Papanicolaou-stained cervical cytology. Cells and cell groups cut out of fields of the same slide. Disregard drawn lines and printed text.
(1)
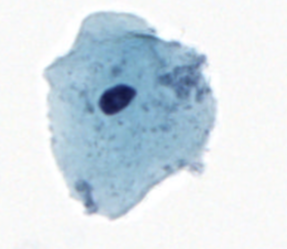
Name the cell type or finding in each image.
Interpretation: intermediate squamous cell(s).
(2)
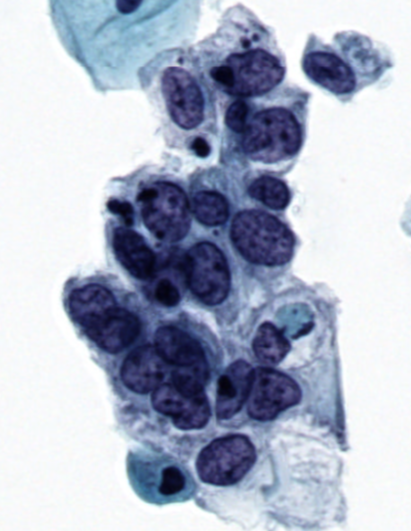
Read as HSIL.
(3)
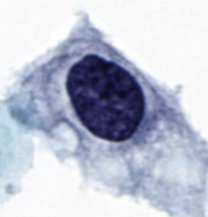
This shows HSIL.
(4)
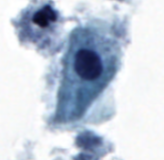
Interpretation: intermediate squamous cell(s).
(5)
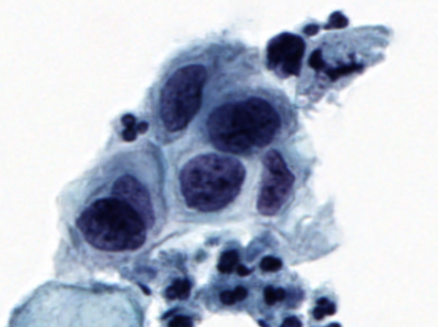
HSIL.
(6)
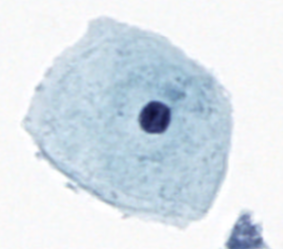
Superficial squamous cell(s).